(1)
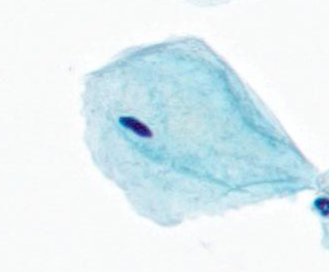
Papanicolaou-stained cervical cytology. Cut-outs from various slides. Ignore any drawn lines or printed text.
Finding: superficial squamous cell(s)
Category: normal cellular component
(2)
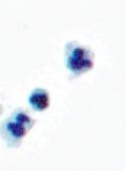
Finding: polymorphonuclear neutrophil(s)
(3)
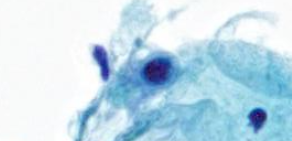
Finding: squamous metaplasia
Category: non-neoplastic finding
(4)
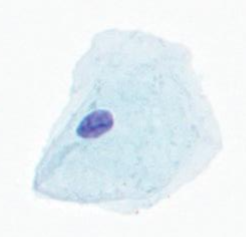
Finding: intermediate squamous cell(s)
Category: normal cellular component